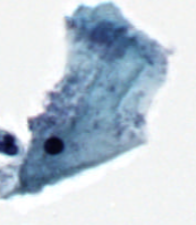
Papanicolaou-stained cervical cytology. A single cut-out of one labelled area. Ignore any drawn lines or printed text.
{"finding": "superficial squamous cell(s)", "category": "normal cellular component"}